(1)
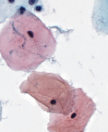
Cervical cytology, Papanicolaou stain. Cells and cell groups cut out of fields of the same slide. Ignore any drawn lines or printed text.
Seen here: superficial squamous cell(s) (category: normal cellular component).
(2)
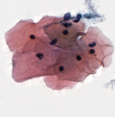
Seen here: superficial squamous cell(s) (category: normal cellular component).
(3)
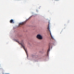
The finding here is superficial squamous cell(s).
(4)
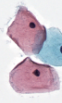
This shows superficial squamous cell(s).
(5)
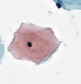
Interpretation: superficial squamous cell(s).